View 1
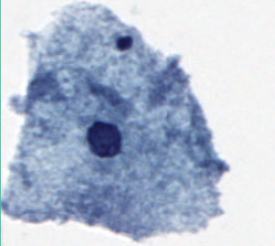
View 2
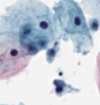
Cervical cytology, Papanicolaou stain.
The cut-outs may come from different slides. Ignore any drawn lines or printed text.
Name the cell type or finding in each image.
View 1: shift in flora suggestive of bacterial vaginosis
View 2: Trichomonas vaginalis